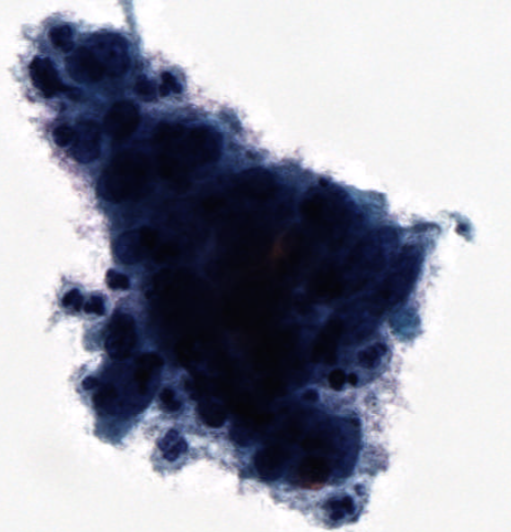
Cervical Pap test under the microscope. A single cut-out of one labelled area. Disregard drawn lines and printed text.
{"finding": "atypical glandular cells, NOS", "category": "epithelial cell abnormality, glandular"}